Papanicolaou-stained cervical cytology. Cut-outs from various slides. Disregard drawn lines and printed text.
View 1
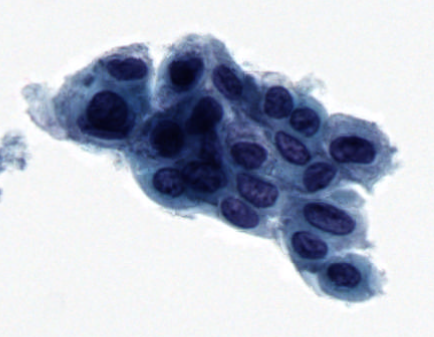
Finding: HSIL
Category: epithelial cell abnormality, squamous
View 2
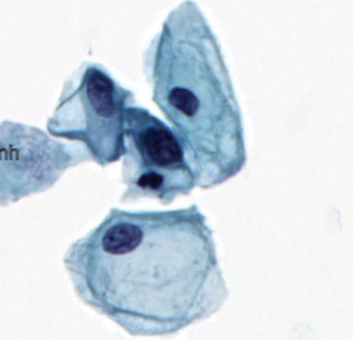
Finding: intermediate squamous cell(s)
Category: normal cellular component
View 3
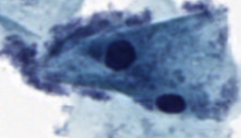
Finding: Gardnerella vaginalis
Category: organism
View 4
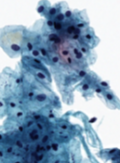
Finding: atypical squamous cells of undetermined significance (ASC-US)
Category: epithelial cell abnormality, squamous
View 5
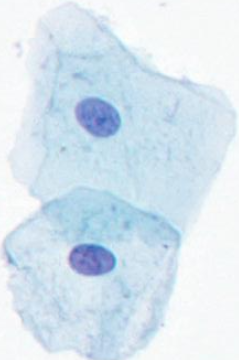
Finding: intermediate squamous cell(s)
Category: normal cellular component
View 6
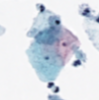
Finding: superficial squamous cell(s)
Category: normal cellular component